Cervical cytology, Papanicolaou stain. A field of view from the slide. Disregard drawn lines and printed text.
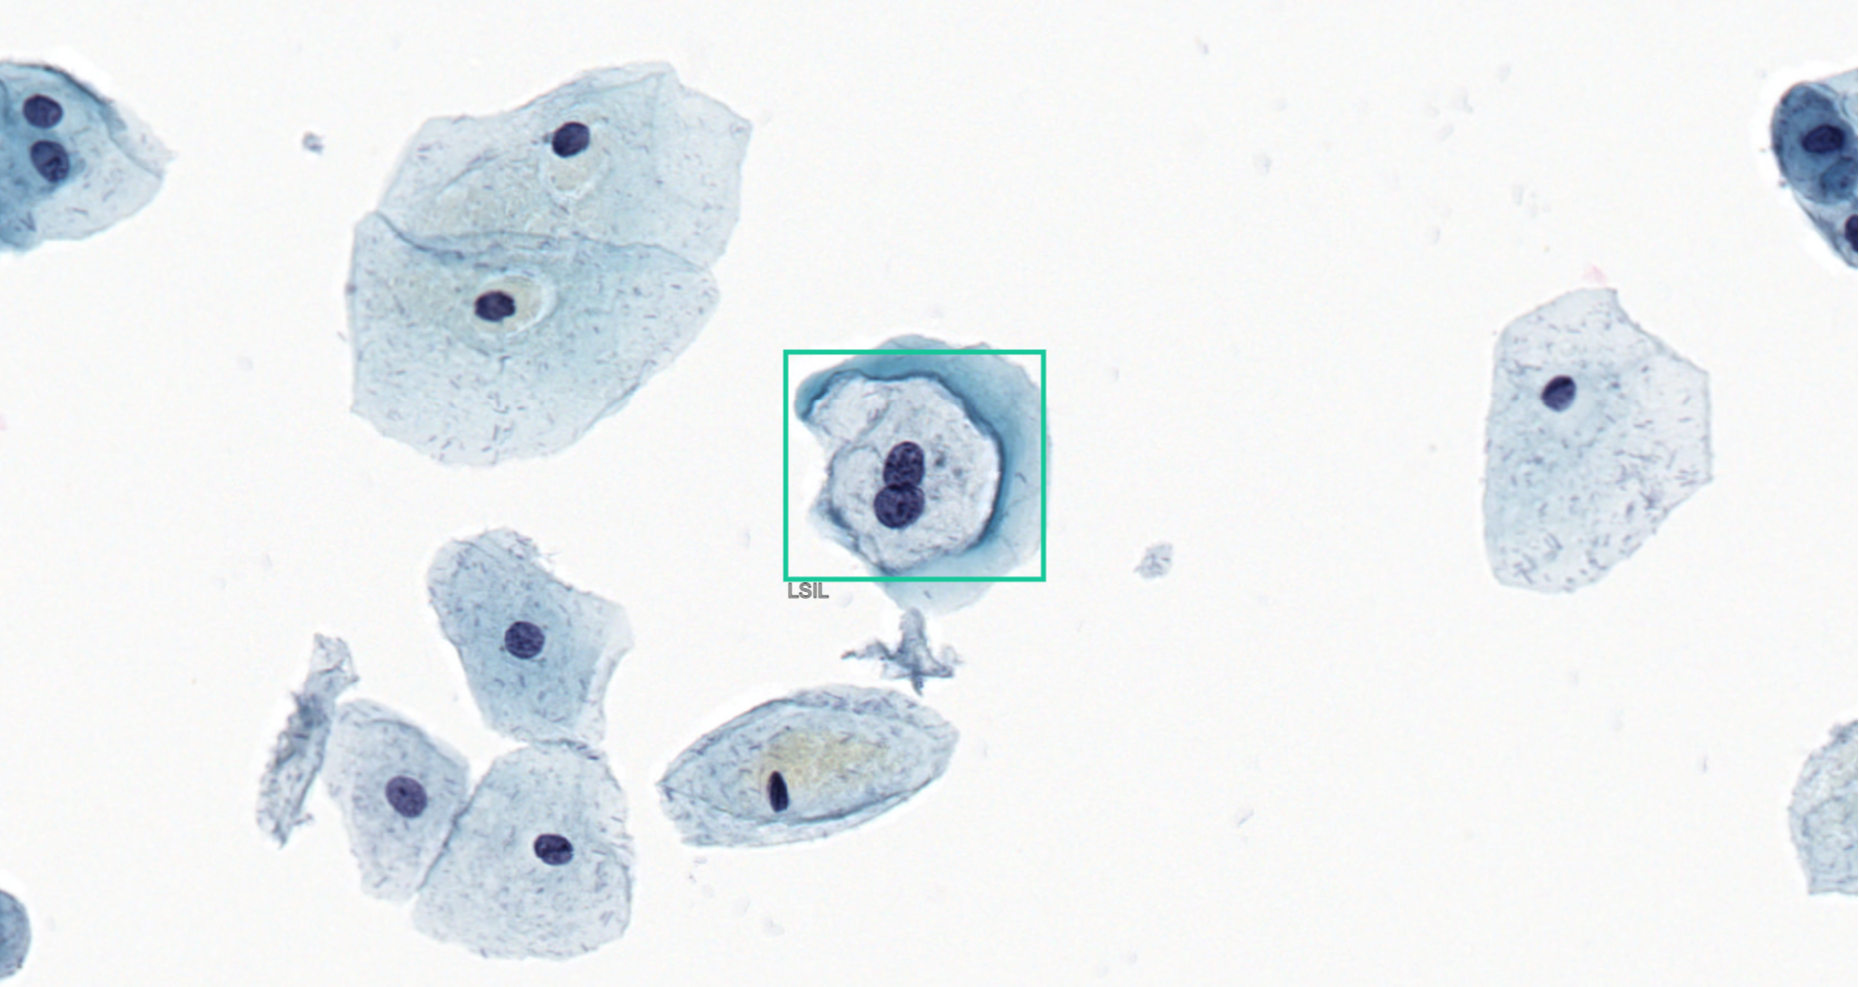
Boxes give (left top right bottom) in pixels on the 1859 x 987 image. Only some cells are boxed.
1. LSIL: (786 353 1044 580)